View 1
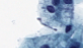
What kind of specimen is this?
Gynecologic cytology (Pap test).
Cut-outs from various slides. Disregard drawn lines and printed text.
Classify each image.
This shows Candida spp.
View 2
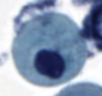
Parabasal cell(s). Category: normal cellular component.
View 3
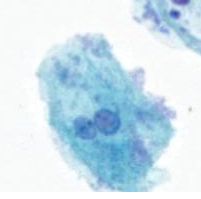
Gardnerella vaginalis. Category: organism.
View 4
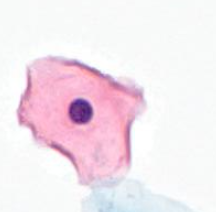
Read as superficial squamous cell(s).
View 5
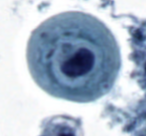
The finding here is squamous metaplasia.
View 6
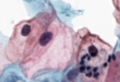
The finding here is atypical squamous cells of undetermined significance (ASC-US).
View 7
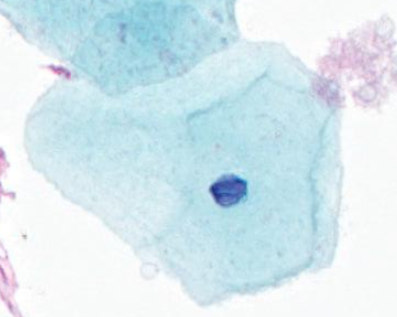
Read as intermediate squamous cell(s).
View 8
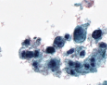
This shows atypical squamous cells, cannot exclude HSIL (ASC-H).